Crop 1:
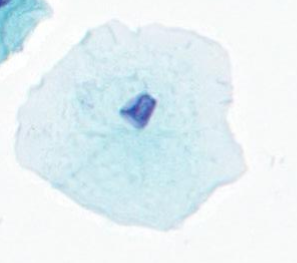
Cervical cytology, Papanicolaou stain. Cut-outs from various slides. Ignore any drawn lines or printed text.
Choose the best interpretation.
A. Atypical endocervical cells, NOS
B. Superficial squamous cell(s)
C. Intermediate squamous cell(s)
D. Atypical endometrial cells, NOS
C. Intermediate squamous cell(s)
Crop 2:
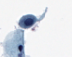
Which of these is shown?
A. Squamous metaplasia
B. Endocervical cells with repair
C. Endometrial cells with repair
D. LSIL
A. Squamous metaplasia
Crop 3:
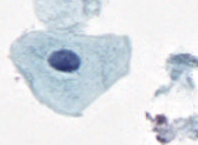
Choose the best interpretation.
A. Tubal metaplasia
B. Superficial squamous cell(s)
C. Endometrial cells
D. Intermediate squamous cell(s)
D. Intermediate squamous cell(s)